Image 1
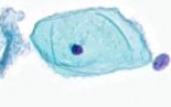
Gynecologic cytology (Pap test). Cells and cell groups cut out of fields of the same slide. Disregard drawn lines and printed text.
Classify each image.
This shows superficial squamous cell(s).
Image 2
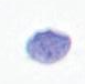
Read as lymphocyte(s).
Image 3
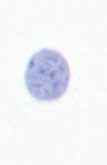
Lymphocyte(s).
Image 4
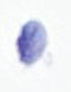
Lymphocyte(s).